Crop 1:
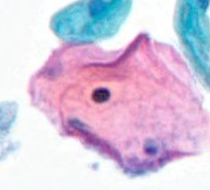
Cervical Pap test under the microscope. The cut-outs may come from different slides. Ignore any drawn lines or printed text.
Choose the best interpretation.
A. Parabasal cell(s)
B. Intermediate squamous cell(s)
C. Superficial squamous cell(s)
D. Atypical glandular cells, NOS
C. Superficial squamous cell(s)
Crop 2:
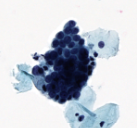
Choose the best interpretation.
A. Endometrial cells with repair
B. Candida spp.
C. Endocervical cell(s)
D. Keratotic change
C. Endocervical cell(s)
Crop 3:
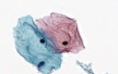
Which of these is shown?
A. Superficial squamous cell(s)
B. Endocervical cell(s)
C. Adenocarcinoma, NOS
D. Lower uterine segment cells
A. Superficial squamous cell(s)